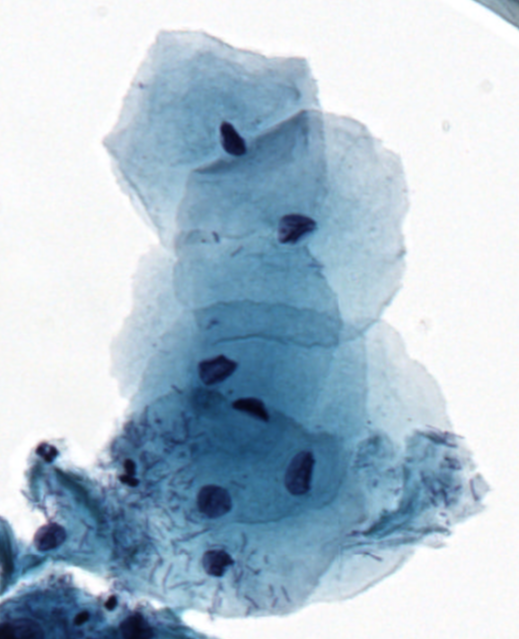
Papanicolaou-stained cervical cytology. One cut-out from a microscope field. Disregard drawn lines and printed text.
Intermediate squamous cell(s). Category: normal cellular component.